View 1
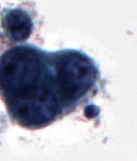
Pap test, light microscopy.
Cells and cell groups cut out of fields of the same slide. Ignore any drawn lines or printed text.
Seen here: adenocarcinoma, not otherwise specified (category: epithelial cell abnormality, glandular).
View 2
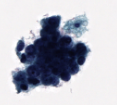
Interpretation: atypical glandular cells, favor neoplastic (AGC-FN).
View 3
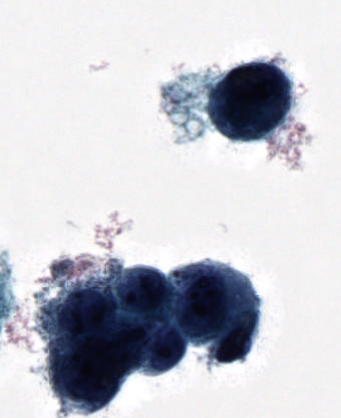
This shows adenocarcinoma, not otherwise specified.
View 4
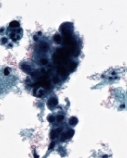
Read as atypical glandular cells, favor neoplastic (AGC-FN).
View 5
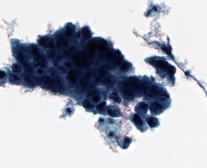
This shows atypical glandular cells, favor neoplastic (AGC-FN).
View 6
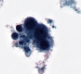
Adenocarcinoma, not otherwise specified. Category: epithelial cell abnormality, glandular.
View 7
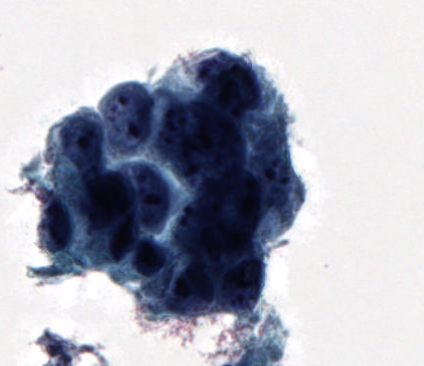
Interpretation: adenocarcinoma, not otherwise specified.
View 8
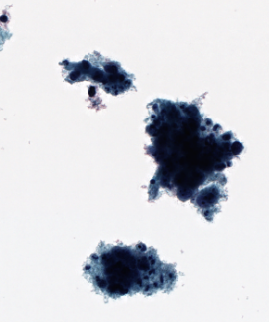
Read as atypical glandular cells, favor neoplastic (AGC-FN).